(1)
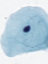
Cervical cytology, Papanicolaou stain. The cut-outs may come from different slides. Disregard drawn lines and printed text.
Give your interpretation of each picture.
The finding here is intermediate squamous cell(s).
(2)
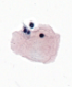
Superficial squamous cell(s). Category: normal cellular component.
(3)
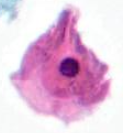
Superficial squamous cell(s).
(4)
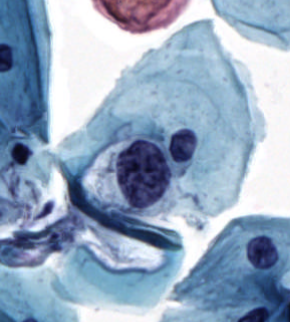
This shows LSIL.